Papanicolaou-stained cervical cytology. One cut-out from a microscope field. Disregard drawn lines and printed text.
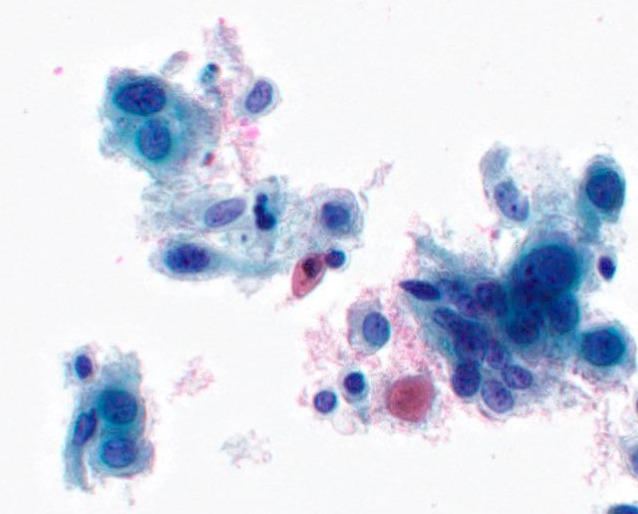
Read as squamous cell carcinoma.